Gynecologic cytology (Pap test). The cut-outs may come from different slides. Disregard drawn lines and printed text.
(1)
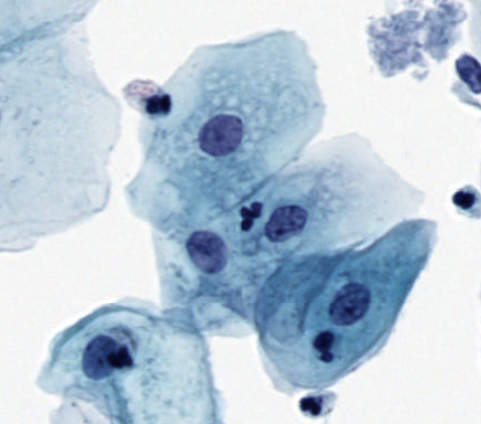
Read as ASC-US.
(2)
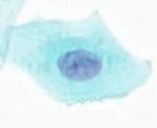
ASC-US.
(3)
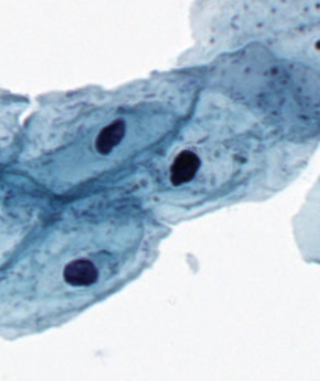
This shows intermediate squamous cell(s).
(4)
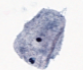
Shift in flora suggestive of bacterial vaginosis.